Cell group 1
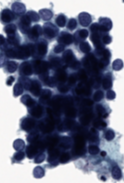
Cervical Pap test under the microscope.
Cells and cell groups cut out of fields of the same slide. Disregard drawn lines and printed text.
Finding: endometrial cells
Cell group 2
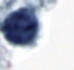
Finding: parabasal cell(s)
Category: normal cellular component
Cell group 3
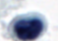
Finding: lymphocyte(s)
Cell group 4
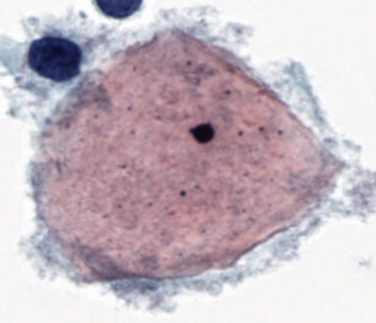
Finding: superficial squamous cell(s)
Category: normal cellular component
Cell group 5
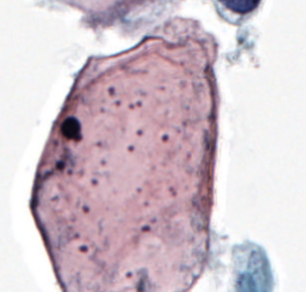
Finding: superficial squamous cell(s)
Category: normal cellular component
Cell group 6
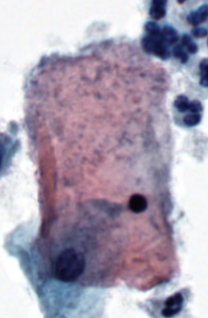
Finding: superficial squamous cell(s)
Category: normal cellular component